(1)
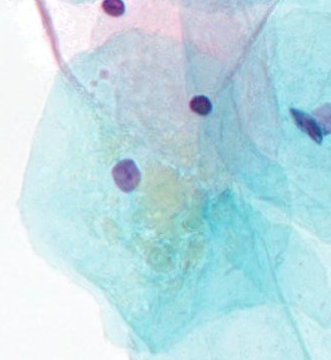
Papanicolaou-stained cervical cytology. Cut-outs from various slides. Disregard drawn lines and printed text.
This shows intermediate squamous cell(s).
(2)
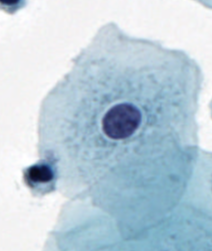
Read as intermediate squamous cell(s).
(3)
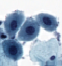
Seen here: parabasal cell(s) (category: normal cellular component).
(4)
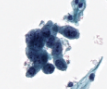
Read as high-grade squamous intraepithelial lesion (HSIL).